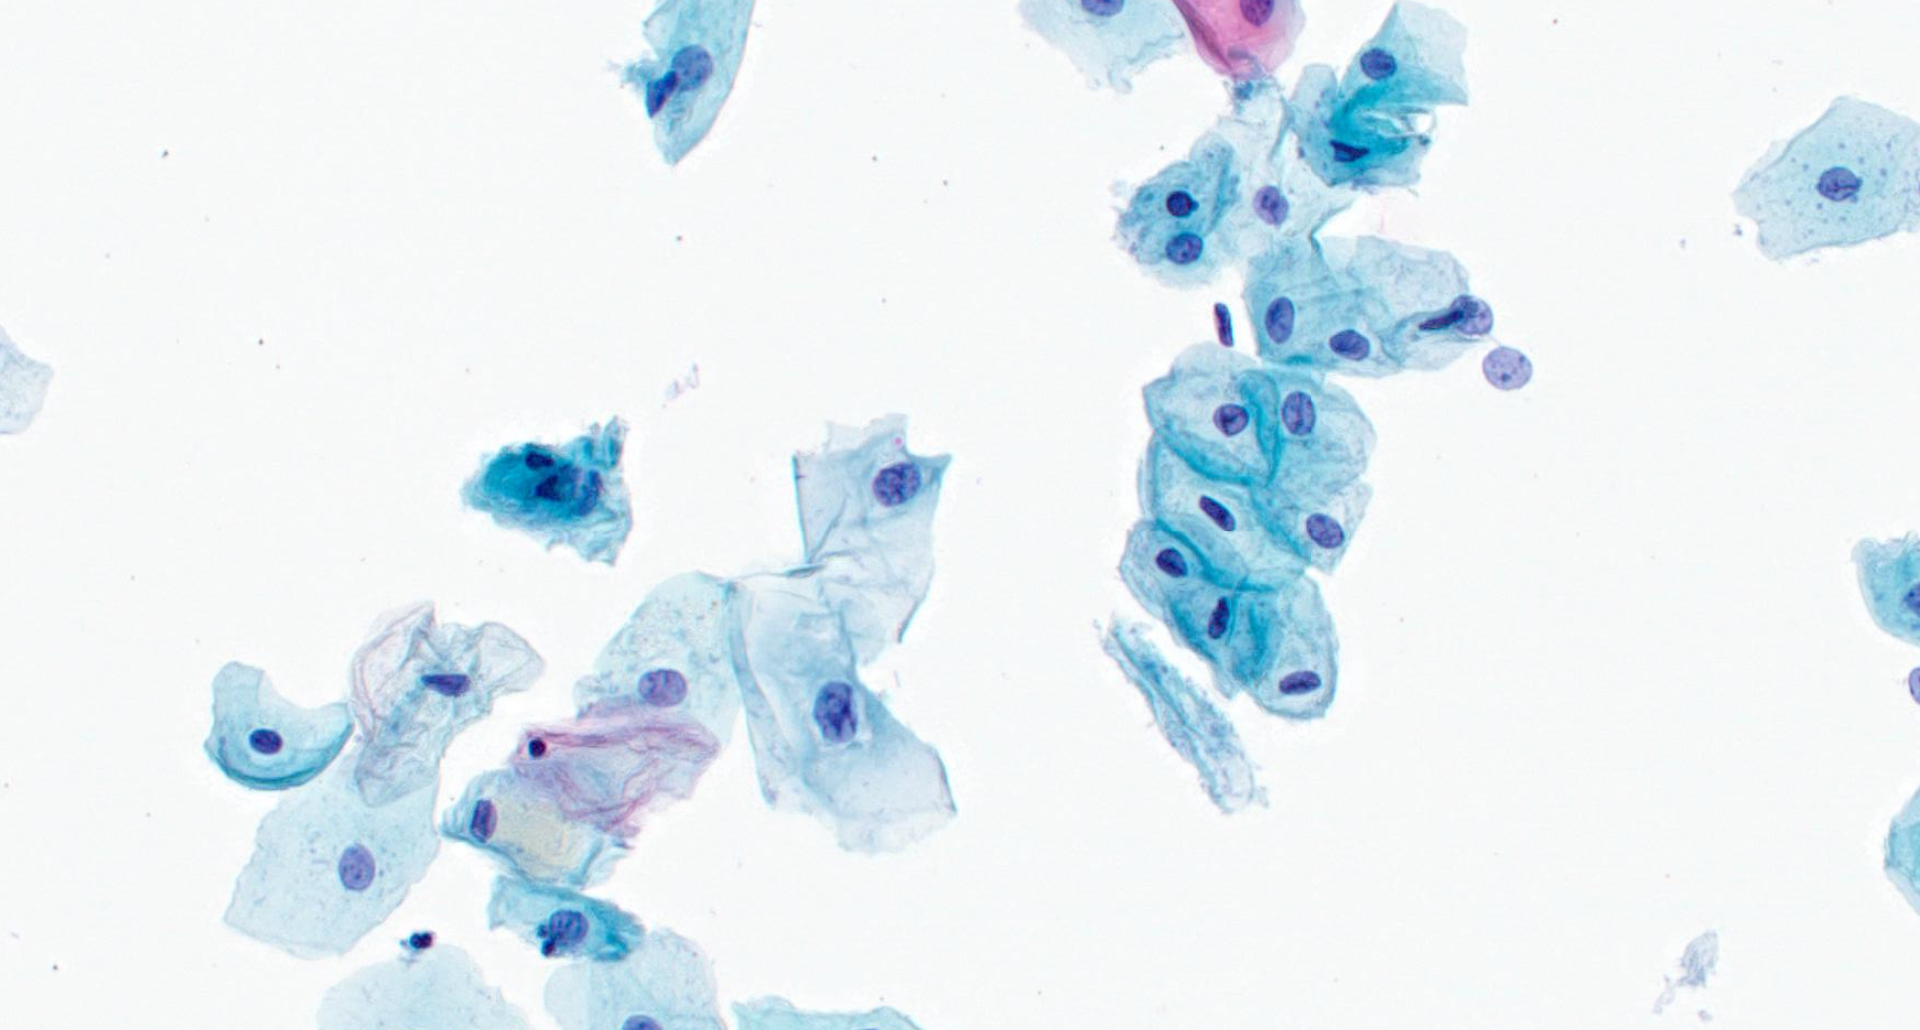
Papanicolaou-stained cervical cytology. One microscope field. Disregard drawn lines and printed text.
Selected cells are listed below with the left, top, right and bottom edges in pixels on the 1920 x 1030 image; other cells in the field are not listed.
- left=189, top=397, right=977, bottom=961: intermediate squamous cell(s)
- left=192, top=618, right=541, bottom=965: intermediate squamous cell(s)
- left=726, top=397, right=995, bottom=873: intermediate squamous cell(s)
- left=1085, top=4, right=1548, bottom=805: intermediate squamous cell(s)